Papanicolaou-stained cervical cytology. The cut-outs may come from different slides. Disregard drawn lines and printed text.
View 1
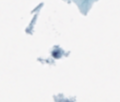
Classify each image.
Trichomonas vaginalis.
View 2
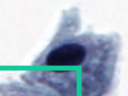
Seen here: parabasal cell(s) (category: normal cellular component).
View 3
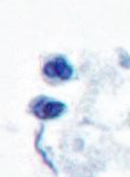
Interpretation: polymorphonuclear neutrophil(s).
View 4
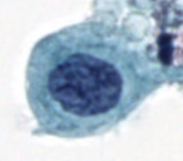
This shows ASC-H.
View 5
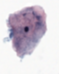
Superficial squamous cell(s).
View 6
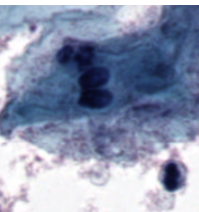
Seen here: intermediate squamous cell(s) (category: normal cellular component).